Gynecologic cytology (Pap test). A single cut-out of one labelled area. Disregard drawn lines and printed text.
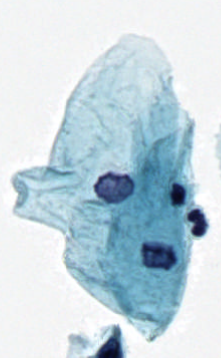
Intermediate squamous cell(s).